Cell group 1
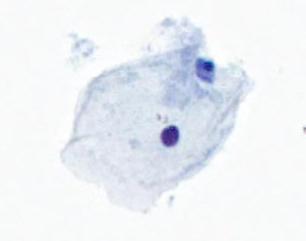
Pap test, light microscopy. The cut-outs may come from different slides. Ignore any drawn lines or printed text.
Finding: superficial squamous cell(s)
Category: normal cellular component
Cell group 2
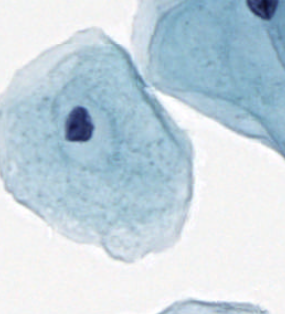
Finding: intermediate squamous cell(s)
Category: normal cellular component
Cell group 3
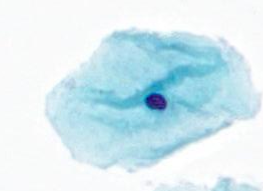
Finding: superficial squamous cell(s)
Category: normal cellular component
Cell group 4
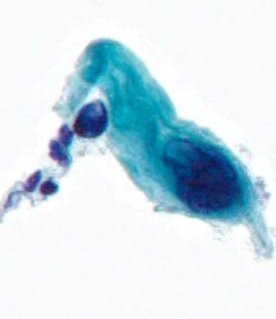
Finding: ASC-H
Category: epithelial cell abnormality, squamous